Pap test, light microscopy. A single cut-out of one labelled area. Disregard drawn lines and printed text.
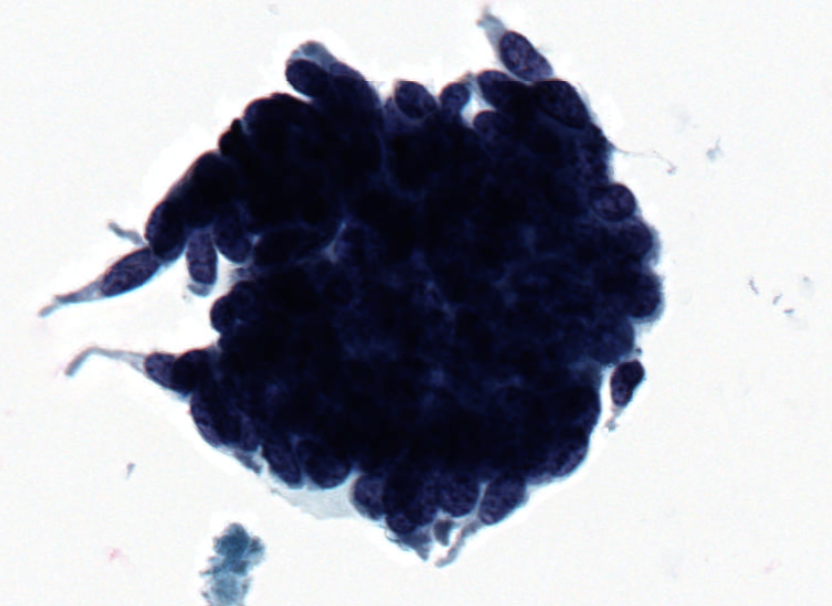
{"finding": "adenocarcinoma, NOS", "category": "epithelial cell abnormality, glandular"}